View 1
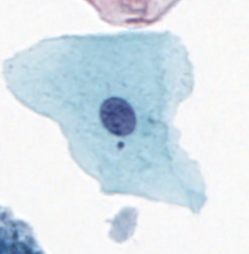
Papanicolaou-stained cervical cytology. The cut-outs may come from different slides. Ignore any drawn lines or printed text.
Seen here: intermediate squamous cell(s) (category: normal cellular component).
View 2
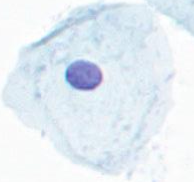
Intermediate squamous cell(s). Category: normal cellular component.
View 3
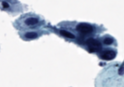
Atypical squamous cells, cannot exclude HSIL (ASC-H). Category: epithelial cell abnormality, squamous.
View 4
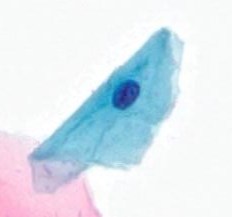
Intermediate squamous cell(s). Category: normal cellular component.
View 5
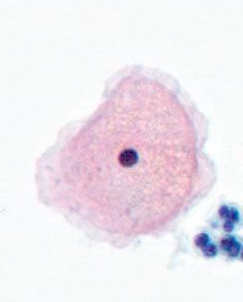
Superficial squamous cell(s). Category: normal cellular component.